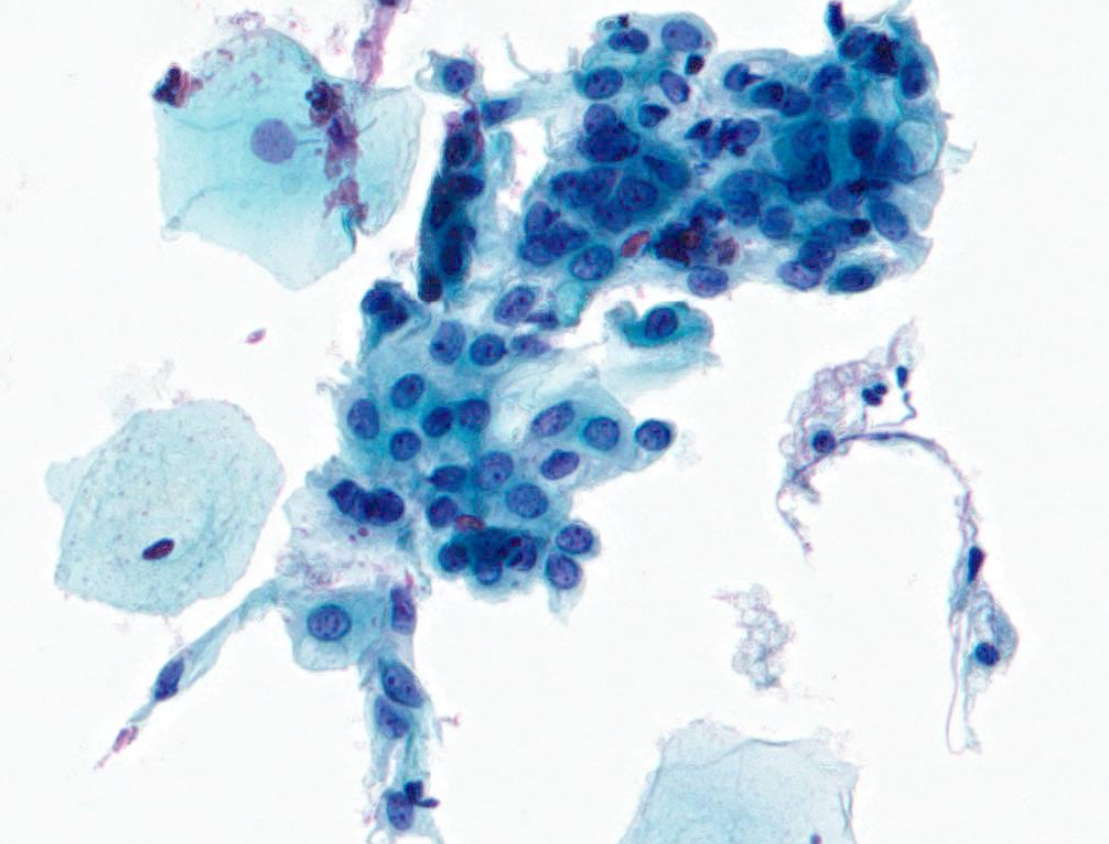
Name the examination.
Cervical Pap test under the microscope.
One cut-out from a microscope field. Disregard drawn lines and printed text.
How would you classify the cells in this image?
Read as squamous metaplasia.